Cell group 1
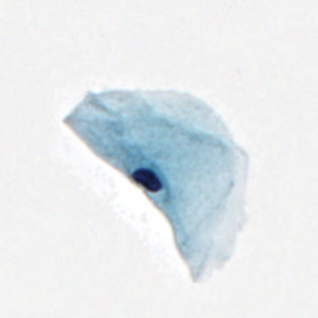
Cervical Pap test under the microscope.
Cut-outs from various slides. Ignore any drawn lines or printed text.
Superficial squamous cell(s). Category: normal cellular component.
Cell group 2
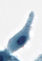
This shows squamous metaplasia.
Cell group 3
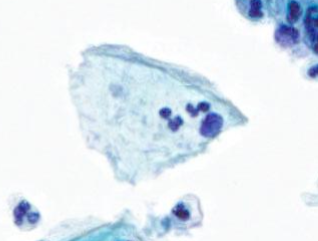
Interpretation: superficial squamous cell(s).
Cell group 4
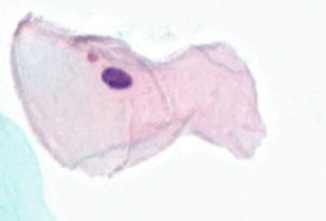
Superficial squamous cell(s).